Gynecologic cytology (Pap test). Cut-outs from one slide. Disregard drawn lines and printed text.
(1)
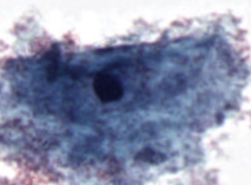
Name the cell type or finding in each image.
Read as Gardnerella vaginalis.
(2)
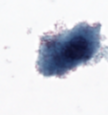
The finding here is HSV-infected cell(s).
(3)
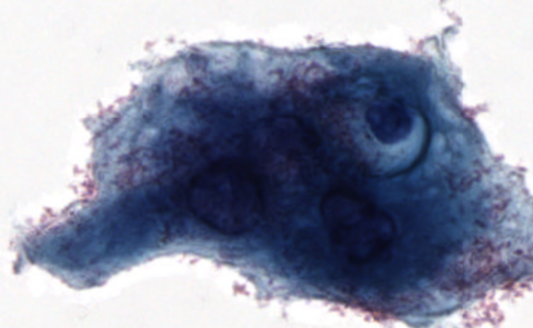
This shows HSV-infected cell(s).
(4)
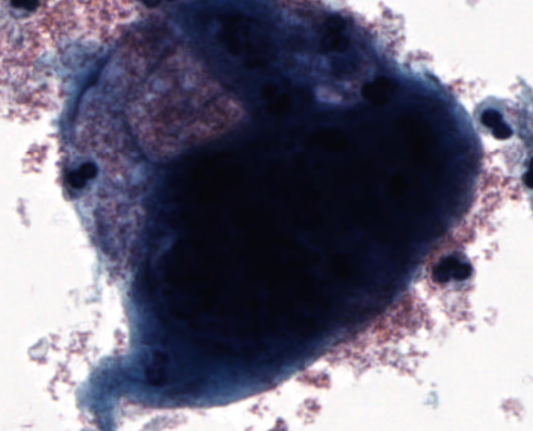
HSV-infected cell(s). Category: organism.
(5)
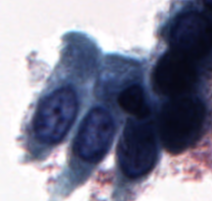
The finding here is endocervical glandular cell(s).
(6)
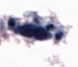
HSV-infected cell(s).